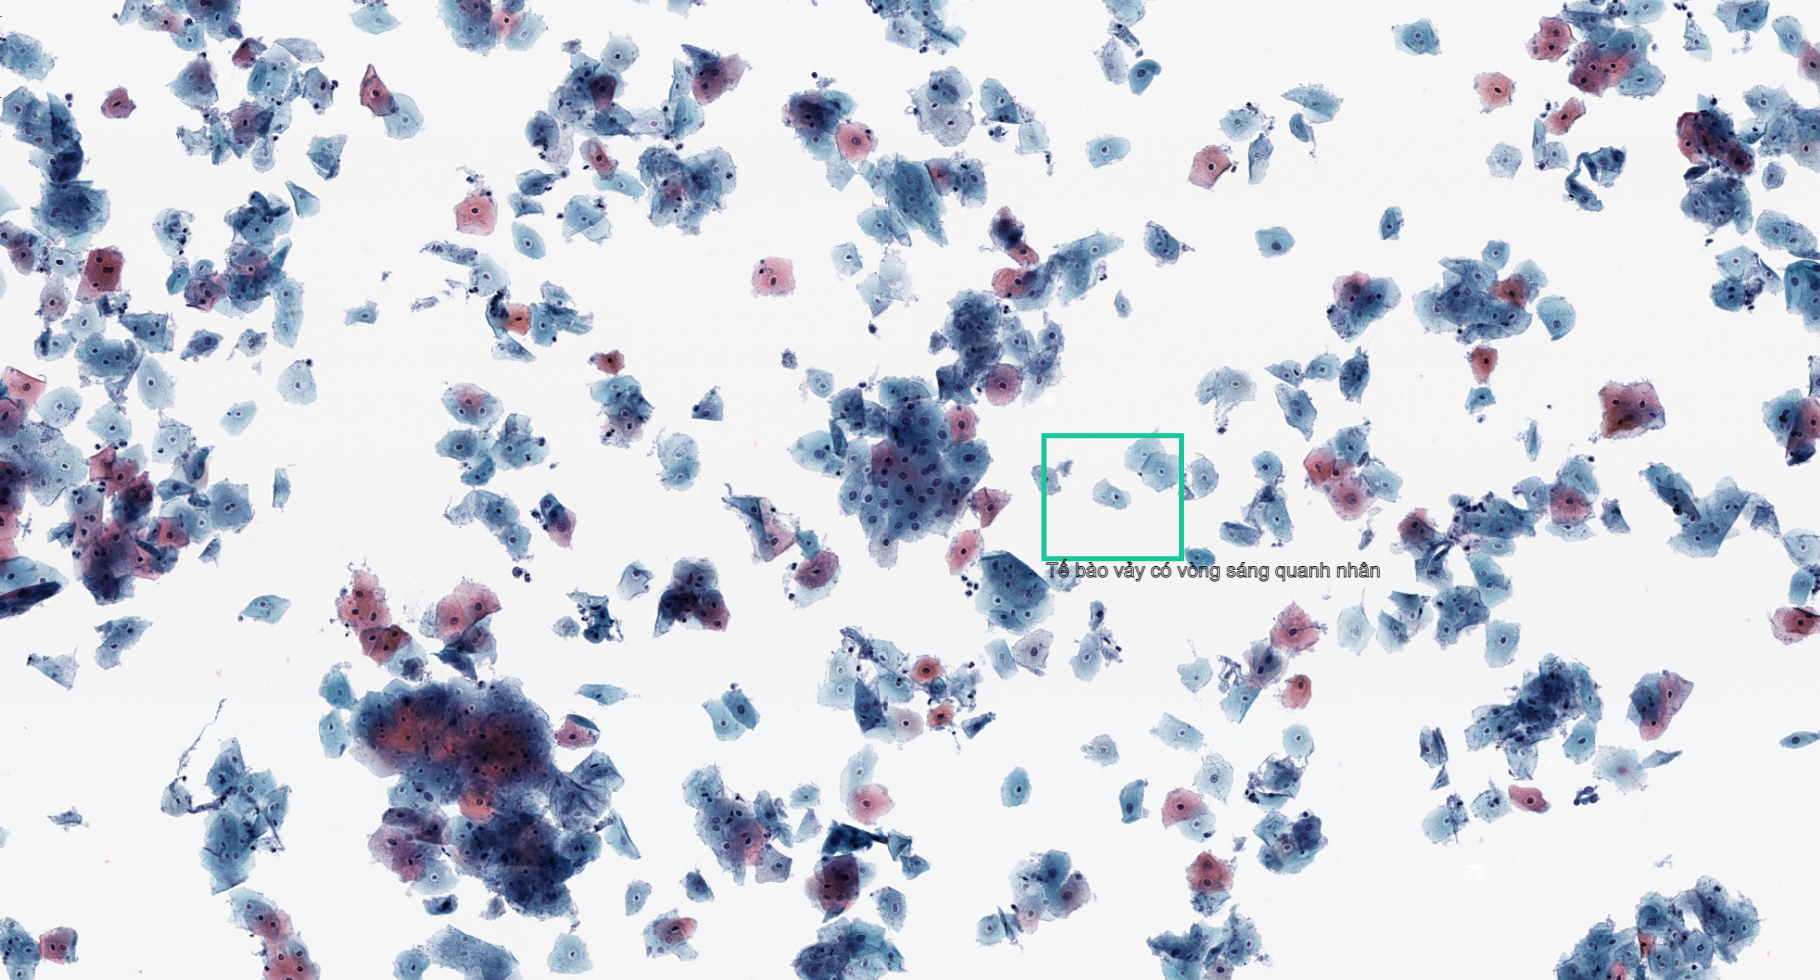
Gynecologic cytology (Pap test).
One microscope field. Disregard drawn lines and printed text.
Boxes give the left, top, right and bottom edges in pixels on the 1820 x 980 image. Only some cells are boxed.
- left=230, top=329, right=370, bottom=447: squamous cell(s) with a perinuclear halo
- left=675, top=195, right=861, bottom=358: squamous cell(s) with a perinuclear halo
- left=939, top=728, right=1094, bottom=851: squamous cell(s) with a perinuclear halo
- left=1044, top=436, right=1181, bottom=559: squamous cell(s) with a perinuclear halo